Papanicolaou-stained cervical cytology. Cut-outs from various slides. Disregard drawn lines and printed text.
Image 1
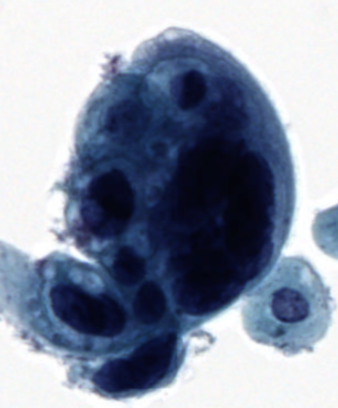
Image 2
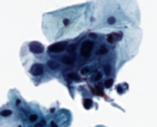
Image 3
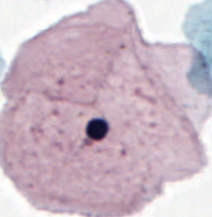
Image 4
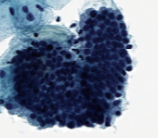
{"image_1": "HSIL", "image_2": "HSIL", "image_3": "superficial squamous cell(s)", "image_4": "endocervical cell(s)"}